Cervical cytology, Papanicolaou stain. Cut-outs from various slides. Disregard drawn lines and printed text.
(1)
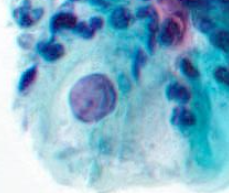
Finding: LSIL
Category: epithelial cell abnormality, squamous
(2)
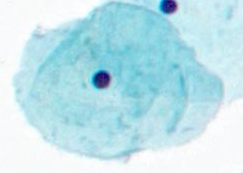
Finding: superficial squamous cell(s)
Category: normal cellular component